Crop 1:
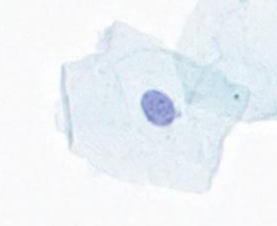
Gynecologic cytology (Pap test).
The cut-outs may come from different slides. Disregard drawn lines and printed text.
Read as intermediate squamous cell(s).
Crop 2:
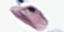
Superficial squamous cell(s). Category: normal cellular component.
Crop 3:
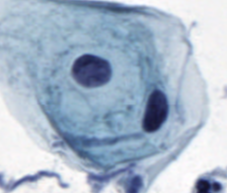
Read as intermediate squamous cell(s).
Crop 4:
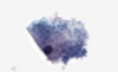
Interpretation: Gardnerella vaginalis.
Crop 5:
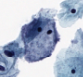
Gardnerella vaginalis.